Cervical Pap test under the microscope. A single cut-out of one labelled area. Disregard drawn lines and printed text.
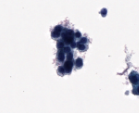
Interpretation: atypical squamous cells, cannot exclude HSIL (ASC-H).